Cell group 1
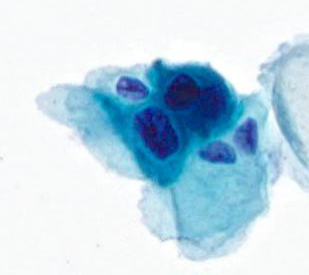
Cervical cytology, Papanicolaou stain.
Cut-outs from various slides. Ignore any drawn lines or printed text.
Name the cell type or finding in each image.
Atypical squamous cells of undetermined significance (ASC-US). Category: epithelial cell abnormality, squamous.
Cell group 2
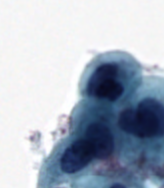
This shows squamous metaplasia.
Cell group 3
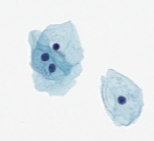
Read as intermediate squamous cell(s).
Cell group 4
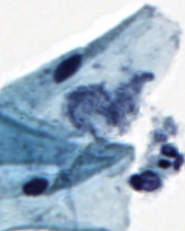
The finding here is superficial squamous cell(s).